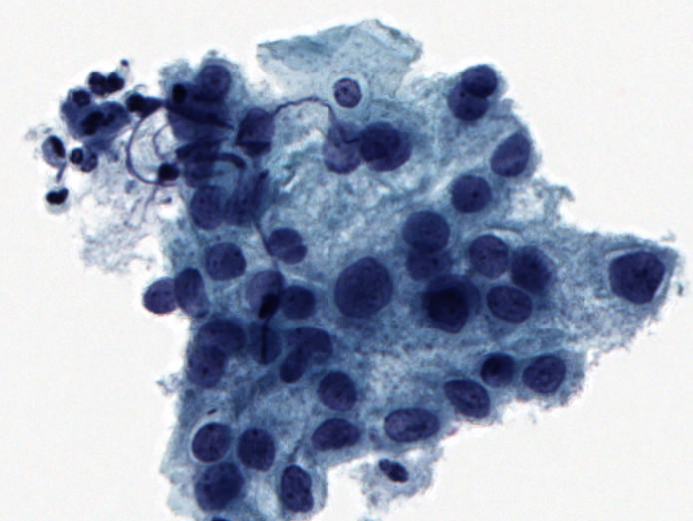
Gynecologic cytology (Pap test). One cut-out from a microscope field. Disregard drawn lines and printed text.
The finding here is LSIL.